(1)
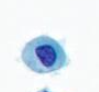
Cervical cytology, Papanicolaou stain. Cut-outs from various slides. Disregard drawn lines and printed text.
Finding: ASC-H
Category: epithelial cell abnormality, squamous
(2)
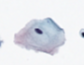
Finding: superficial squamous cell(s)
Category: normal cellular component
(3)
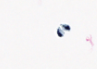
Finding: polymorphonuclear neutrophil(s)
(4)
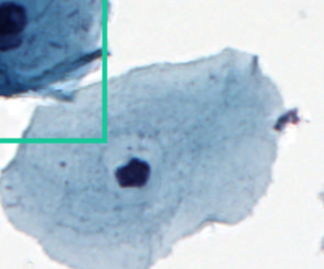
Finding: superficial squamous cell(s)
Category: normal cellular component
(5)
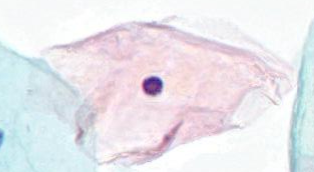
Finding: superficial squamous cell(s)
Category: normal cellular component